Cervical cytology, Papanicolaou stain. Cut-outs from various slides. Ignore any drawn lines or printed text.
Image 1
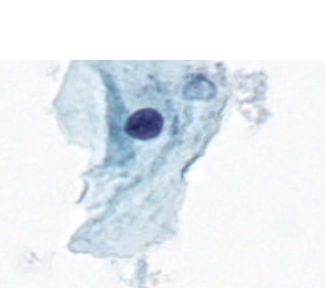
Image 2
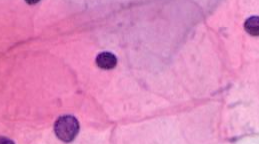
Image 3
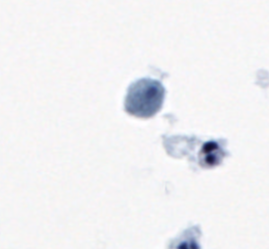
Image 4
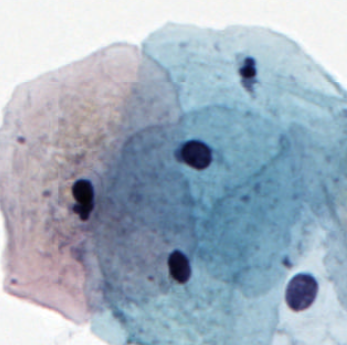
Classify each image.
Image 1: intermediate squamous cell(s)
Image 2: superficial squamous cell(s)
Image 3: Trichomonas vaginalis
Image 4: intermediate squamous cell(s)